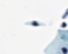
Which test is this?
Cervical Pap test under the microscope.
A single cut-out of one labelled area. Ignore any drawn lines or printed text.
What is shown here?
Seen here: endocervical glandular cell(s) (category: normal cellular component).